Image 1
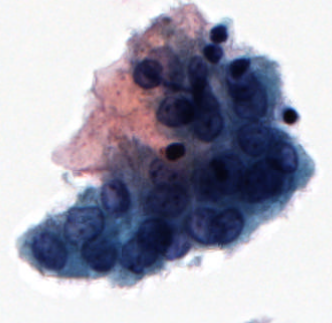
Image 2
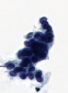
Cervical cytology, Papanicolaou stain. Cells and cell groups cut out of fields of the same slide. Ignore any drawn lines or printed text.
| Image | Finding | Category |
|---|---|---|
| 1 | high-grade squamous intraepithelial lesion (HSIL) | epithelial cell abnormality, squamous |
| 2 | high-grade squamous intraepithelial lesion (HSIL) | epithelial cell abnormality, squamous |